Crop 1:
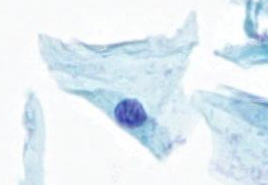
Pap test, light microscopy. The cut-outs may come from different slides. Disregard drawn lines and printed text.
LSIL.
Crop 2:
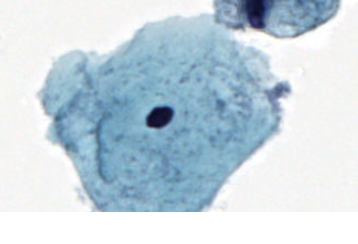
This shows superficial squamous cell(s).
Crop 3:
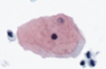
This shows superficial squamous cell(s).
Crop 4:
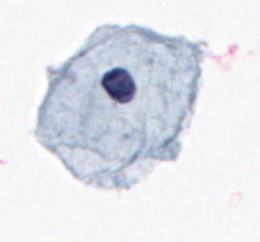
This shows intermediate squamous cell(s).